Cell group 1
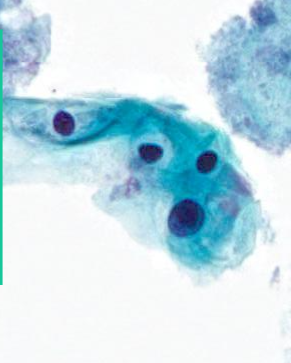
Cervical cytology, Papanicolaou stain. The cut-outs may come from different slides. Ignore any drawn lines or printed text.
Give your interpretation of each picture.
Read as ASC-US.
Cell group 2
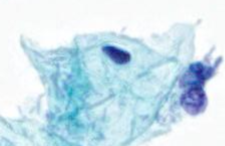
Superficial squamous cell(s). Category: normal cellular component.
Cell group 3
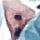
Seen here: keratotic change (category: non-neoplastic finding).
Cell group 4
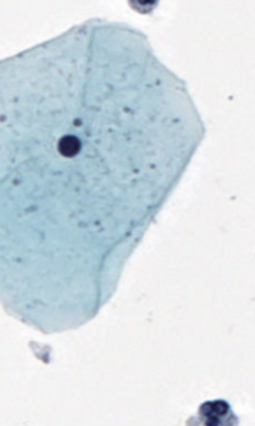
The finding here is superficial squamous cell(s).
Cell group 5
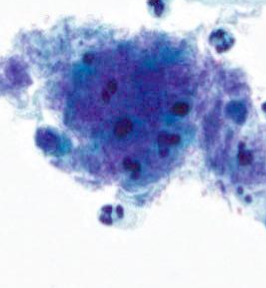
Polymorphonuclear neutrophil(s).